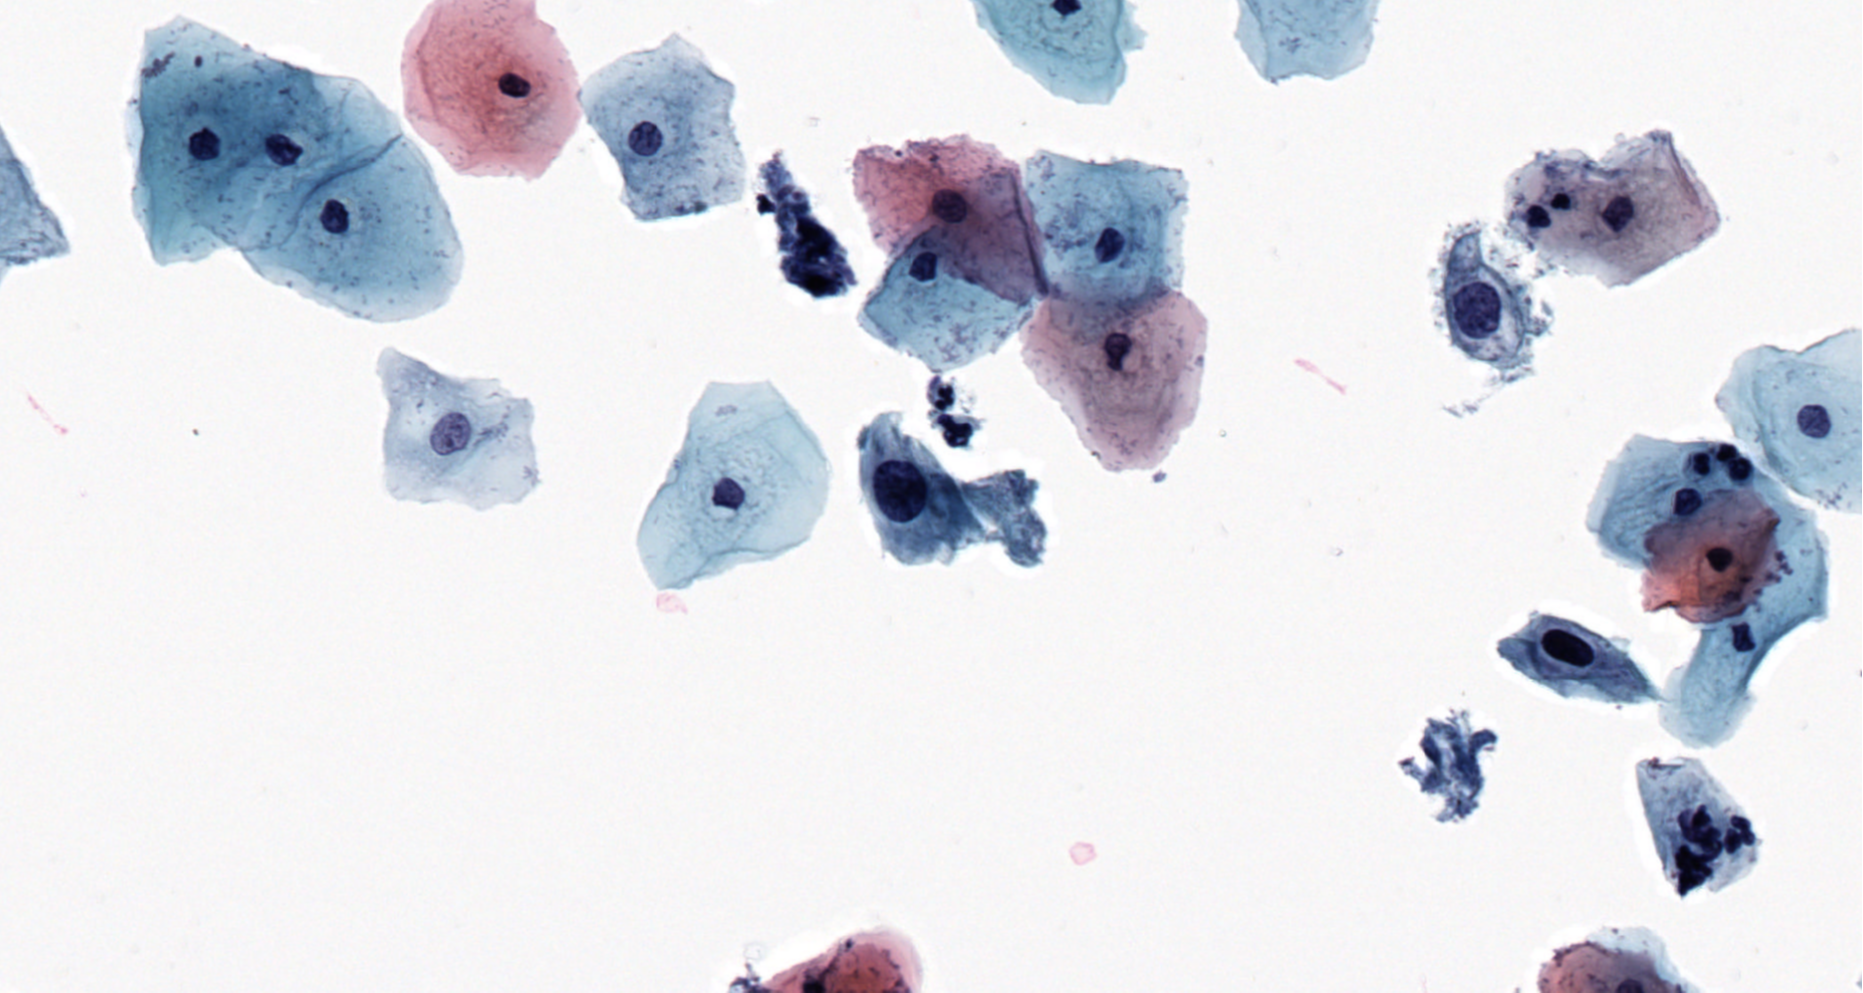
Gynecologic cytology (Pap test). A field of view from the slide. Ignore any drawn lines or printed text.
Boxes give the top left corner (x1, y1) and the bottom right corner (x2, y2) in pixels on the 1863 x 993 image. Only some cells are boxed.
1. Superficial squamous cell(s): x1=375, y1=0, x2=610, y2=181
2. High-grade squamous intraepithelial lesion (HSIL): x1=1402, y1=188, x2=1575, y2=403
3. Low-grade squamous intraepithelial lesion (LSIL): x1=1442, y1=571, x2=1687, y2=725